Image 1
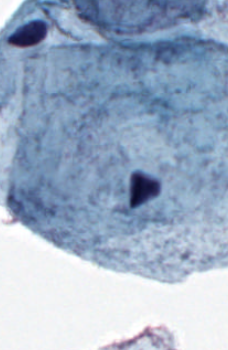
Pap test, light microscopy.
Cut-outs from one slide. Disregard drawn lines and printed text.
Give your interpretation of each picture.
The finding here is intermediate squamous cell(s).
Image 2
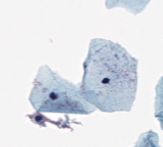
This shows superficial squamous cell(s).
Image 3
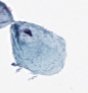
Seen here: intermediate squamous cell(s) (category: normal cellular component).
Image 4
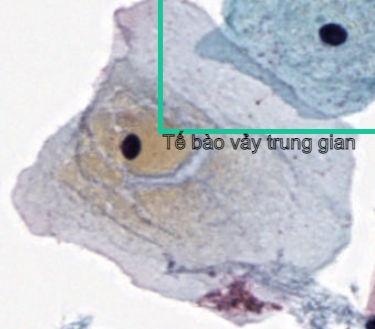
Superficial squamous cell(s). Category: normal cellular component.